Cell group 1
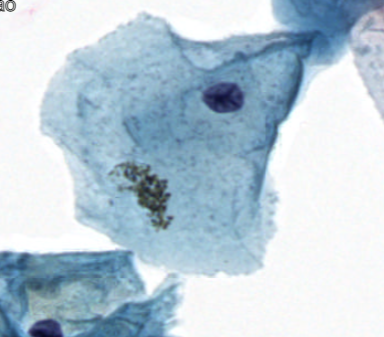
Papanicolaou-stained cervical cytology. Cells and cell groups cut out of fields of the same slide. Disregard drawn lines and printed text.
Finding: intermediate squamous cell(s)
Category: normal cellular component
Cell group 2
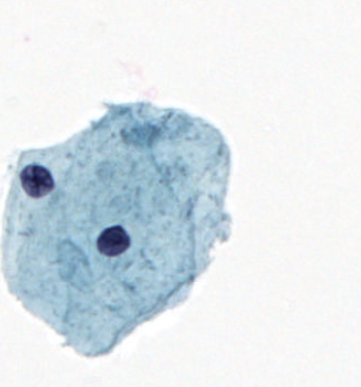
Finding: intermediate squamous cell(s)
Category: normal cellular component